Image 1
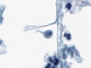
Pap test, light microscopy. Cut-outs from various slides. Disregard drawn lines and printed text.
Finding: Trichomonas vaginalis
Category: organism
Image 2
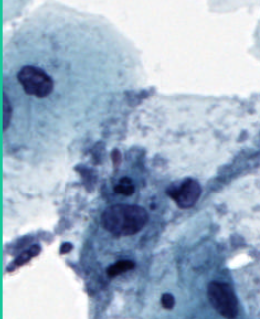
Finding: fungal organisms morphologically consistent with Candida spp.
Category: organism
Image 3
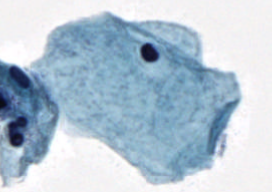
Finding: superficial squamous cell(s)
Category: normal cellular component